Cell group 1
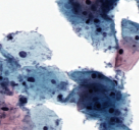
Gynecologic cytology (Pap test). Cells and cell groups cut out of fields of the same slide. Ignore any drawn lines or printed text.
The finding here is shift in flora suggestive of bacterial vaginosis.
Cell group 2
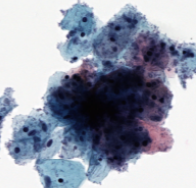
This shows shift in flora suggestive of bacterial vaginosis.
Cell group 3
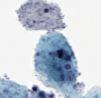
The finding here is shift in flora suggestive of bacterial vaginosis.
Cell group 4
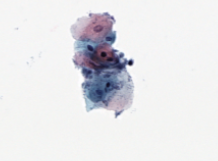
This shows shift in flora suggestive of bacterial vaginosis.
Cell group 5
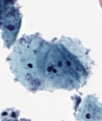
This shows shift in flora suggestive of bacterial vaginosis.
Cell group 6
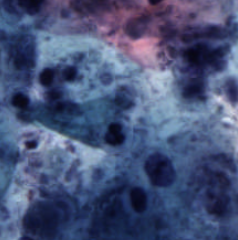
Shift in flora suggestive of bacterial vaginosis.